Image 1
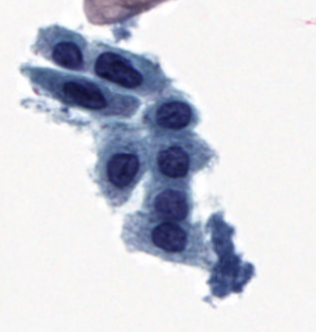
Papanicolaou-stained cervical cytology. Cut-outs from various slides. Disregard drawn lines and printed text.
Read as squamous metaplasia.
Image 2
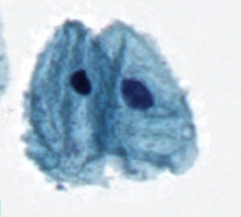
Read as intermediate squamous cell(s).
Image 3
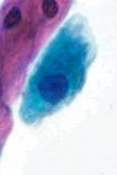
Seen here: squamous metaplasia (category: non-neoplastic finding).
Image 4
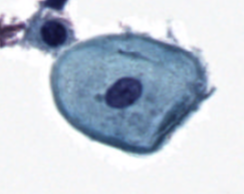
The finding here is squamous metaplasia.
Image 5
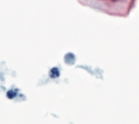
The finding here is Trichomonas vaginalis.